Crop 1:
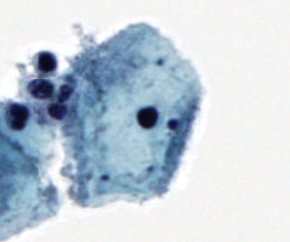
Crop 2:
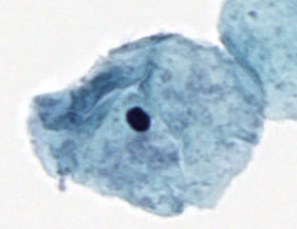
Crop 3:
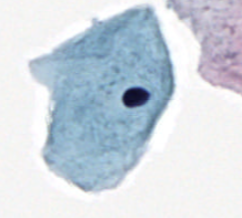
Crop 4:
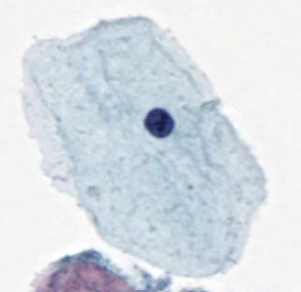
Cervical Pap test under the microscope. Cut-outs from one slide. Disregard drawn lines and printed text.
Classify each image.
Crop 1: superficial squamous cell(s)
Crop 2: superficial squamous cell(s)
Crop 3: superficial squamous cell(s)
Crop 4: intermediate squamous cell(s)